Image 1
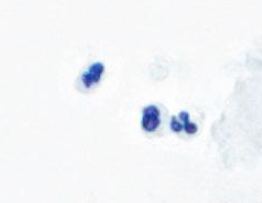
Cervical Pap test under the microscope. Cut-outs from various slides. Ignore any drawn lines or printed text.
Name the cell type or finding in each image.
Polymorphonuclear neutrophil(s).
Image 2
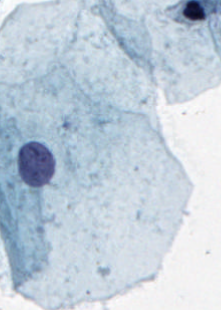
Read as intermediate squamous cell(s).
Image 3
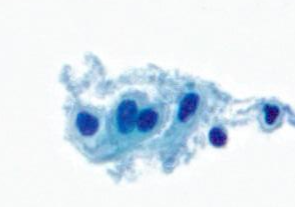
Squamous metaplasia.
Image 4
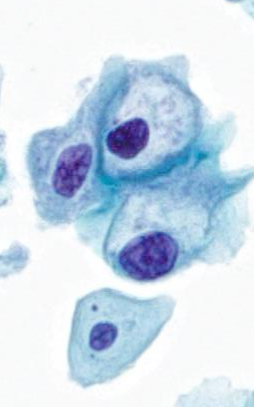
Read as low-grade squamous intraepithelial lesion (LSIL).
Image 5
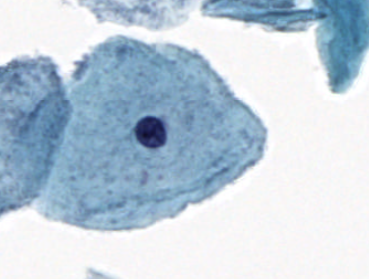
Interpretation: superficial squamous cell(s).